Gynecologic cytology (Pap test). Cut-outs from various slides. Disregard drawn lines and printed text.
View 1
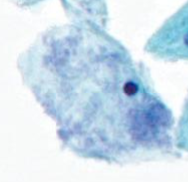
{"finding": "Gardnerella vaginalis", "category": "organism"}
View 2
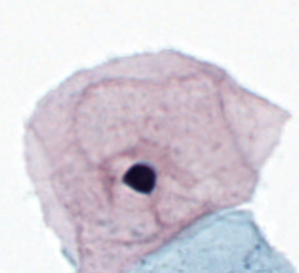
{"finding": "superficial squamous cell(s)", "category": "normal cellular component"}
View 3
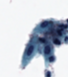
{"finding": "squamous metaplasia", "category": "non-neoplastic finding"}
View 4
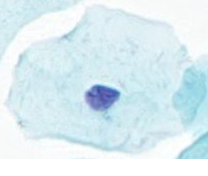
{"finding": "intermediate squamous cell(s)", "category": "normal cellular component"}
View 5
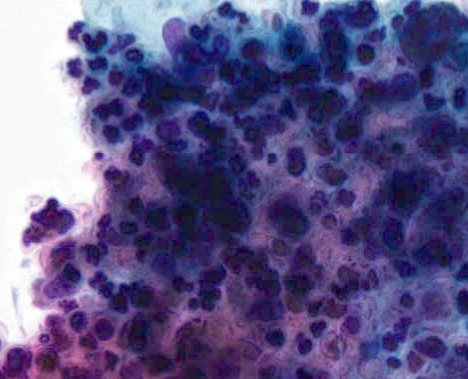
{"finding": "HSIL", "category": "epithelial cell abnormality, squamous"}
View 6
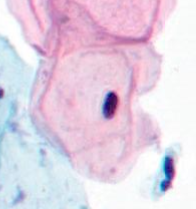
{"finding": "superficial squamous cell(s)", "category": "normal cellular component"}